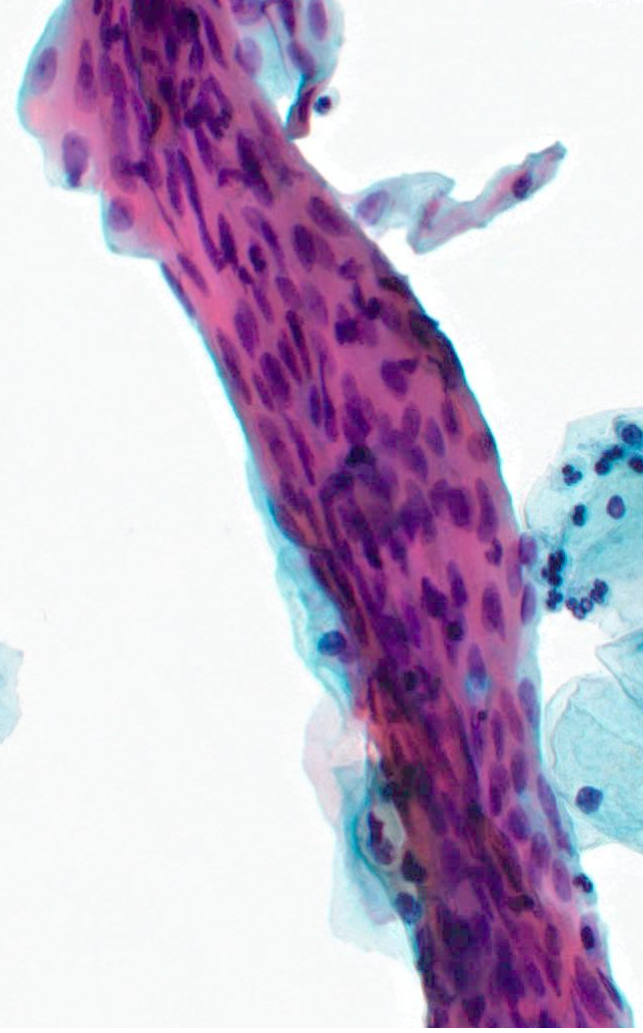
Gynecologic cytology (Pap test).
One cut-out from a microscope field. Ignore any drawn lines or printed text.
Finding: squamous metaplasia
Category: non-neoplastic finding